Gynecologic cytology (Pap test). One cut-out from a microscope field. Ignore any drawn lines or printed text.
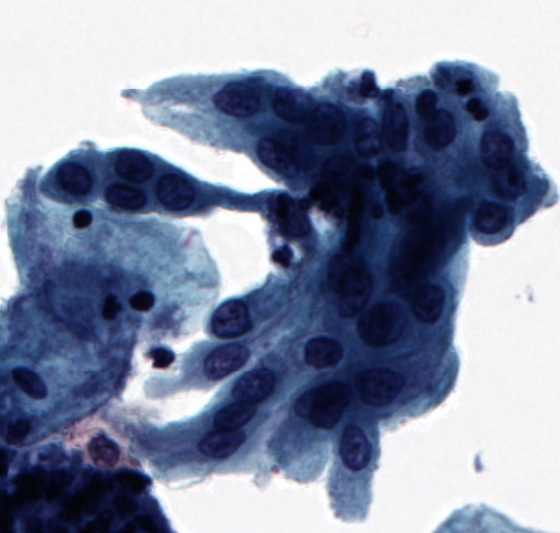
{"finding": "endocervical cell(s)", "category": "normal cellular component"}